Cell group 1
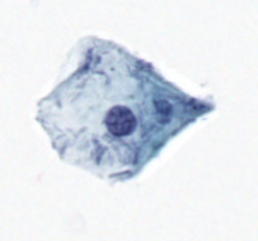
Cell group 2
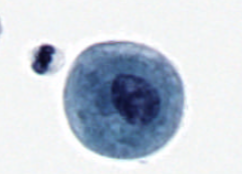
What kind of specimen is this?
Papanicolaou-stained cervical cytology.
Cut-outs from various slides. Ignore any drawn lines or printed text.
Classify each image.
Cell group 1: intermediate squamous cell(s)
Cell group 2: parabasal cell(s)